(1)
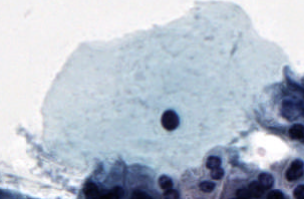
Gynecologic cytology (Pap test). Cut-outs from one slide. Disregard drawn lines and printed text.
Seen here: superficial squamous cell(s) (category: normal cellular component).
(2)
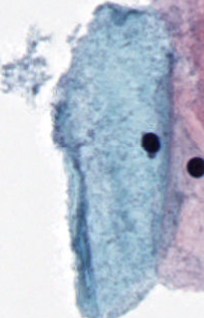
The finding here is superficial squamous cell(s).
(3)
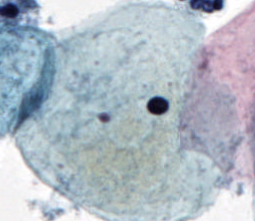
This shows superficial squamous cell(s).
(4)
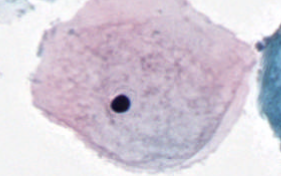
This shows superficial squamous cell(s).
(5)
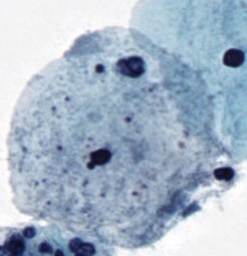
The finding here is superficial squamous cell(s).